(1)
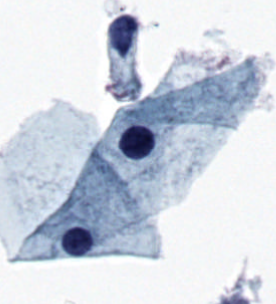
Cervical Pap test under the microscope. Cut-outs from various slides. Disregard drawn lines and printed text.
Finding: superficial squamous cell(s)
Category: normal cellular component
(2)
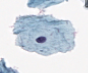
Finding: intermediate squamous cell(s)
Category: normal cellular component
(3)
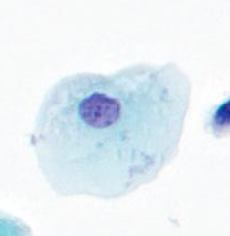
Finding: intermediate squamous cell(s)
Category: normal cellular component